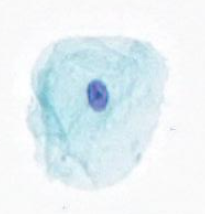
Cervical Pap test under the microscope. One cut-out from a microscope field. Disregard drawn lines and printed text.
Finding: intermediate squamous cell(s)
Category: normal cellular component